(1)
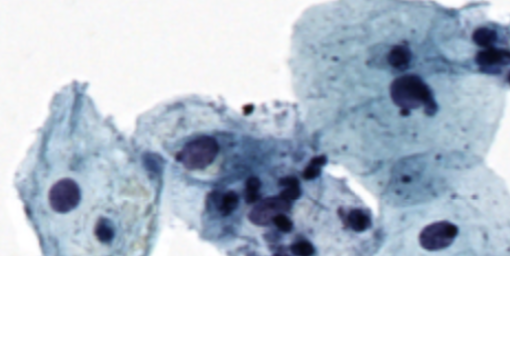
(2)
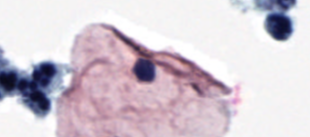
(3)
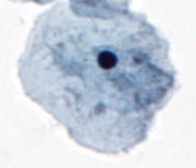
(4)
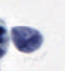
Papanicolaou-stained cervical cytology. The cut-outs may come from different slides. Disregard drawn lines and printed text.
Image 1: intermediate squamous cell(s)
Image 2: superficial squamous cell(s)
Image 3: superficial squamous cell(s)
Image 4: histiocyte(s)